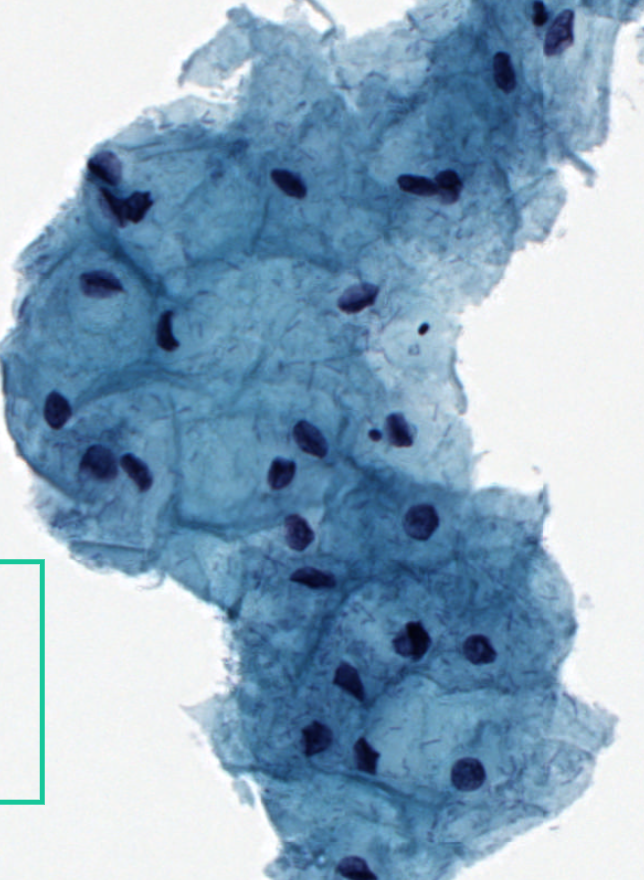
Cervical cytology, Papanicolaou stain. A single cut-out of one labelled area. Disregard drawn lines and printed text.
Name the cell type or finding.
The finding here is intermediate squamous cell(s).